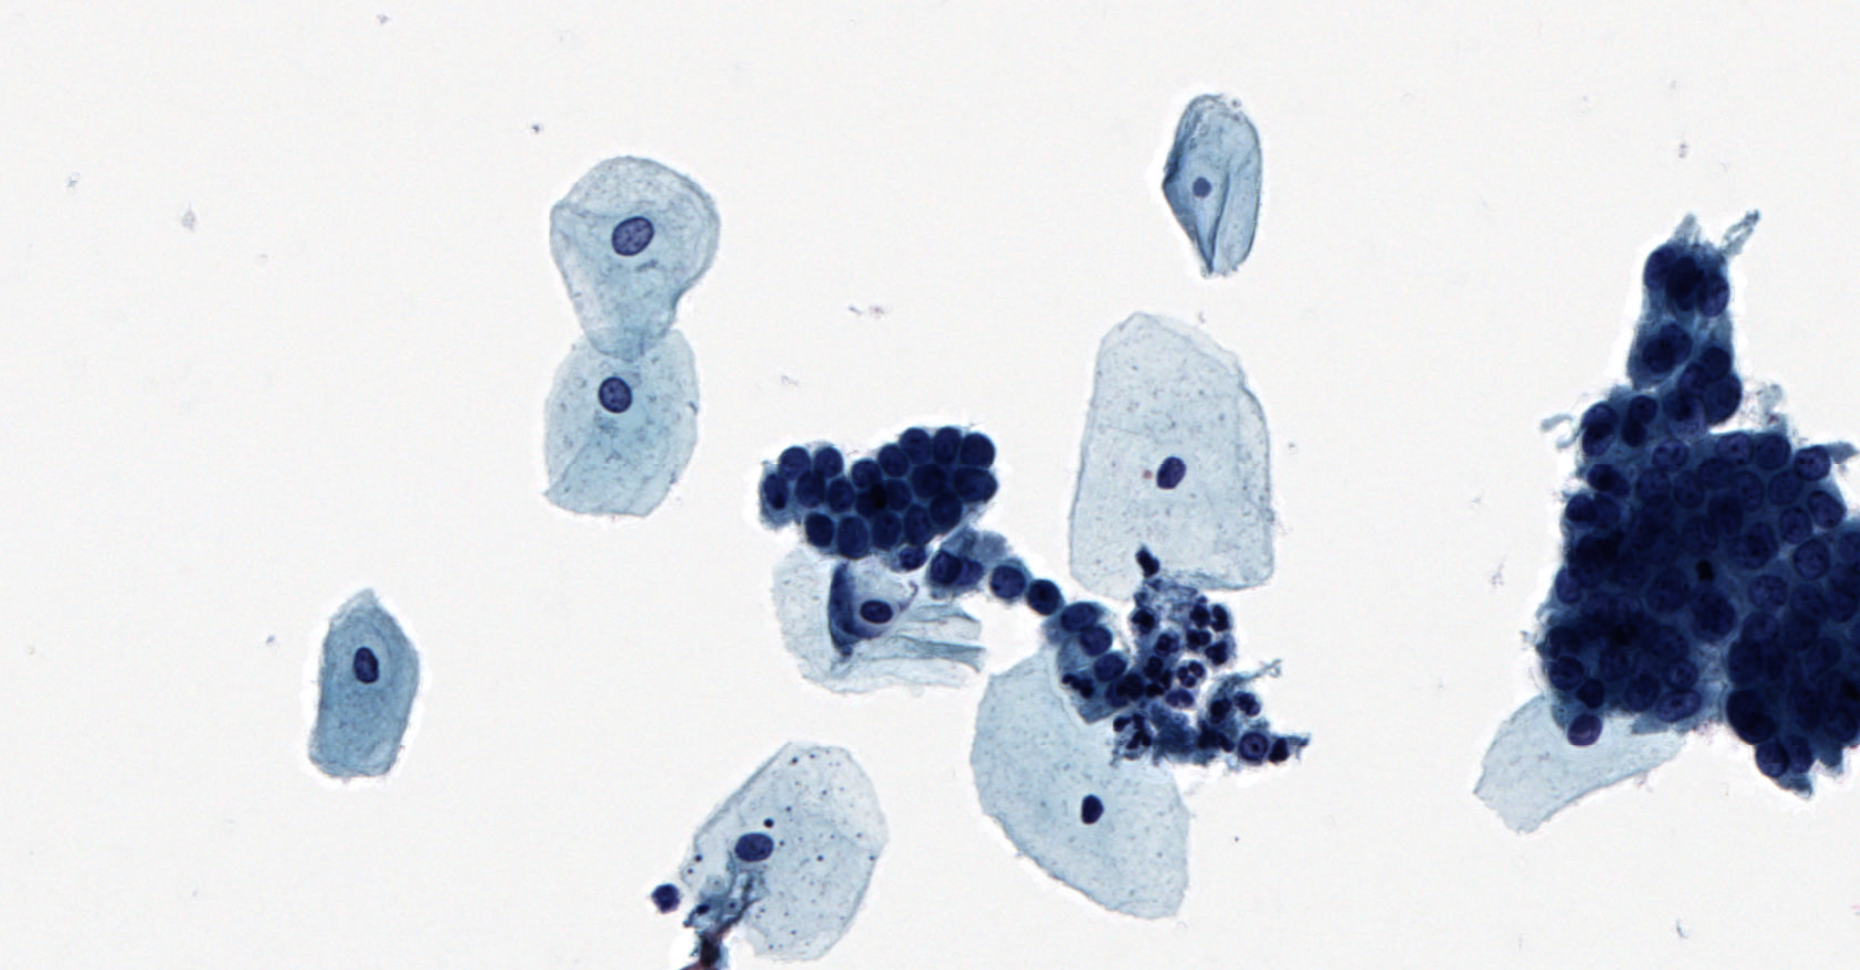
Cervical cytology, Papanicolaou stain.
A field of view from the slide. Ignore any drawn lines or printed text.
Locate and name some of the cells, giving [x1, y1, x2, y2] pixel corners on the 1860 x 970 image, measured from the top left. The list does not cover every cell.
- [262, 574, 483, 823]: intermediate squamous cell(s)
- [435, 130, 719, 545]: intermediate squamous cell(s)
- [745, 394, 1335, 823]: endocervical glandular cell(s)
- [1132, 73, 1355, 300]: intermediate squamous cell(s)